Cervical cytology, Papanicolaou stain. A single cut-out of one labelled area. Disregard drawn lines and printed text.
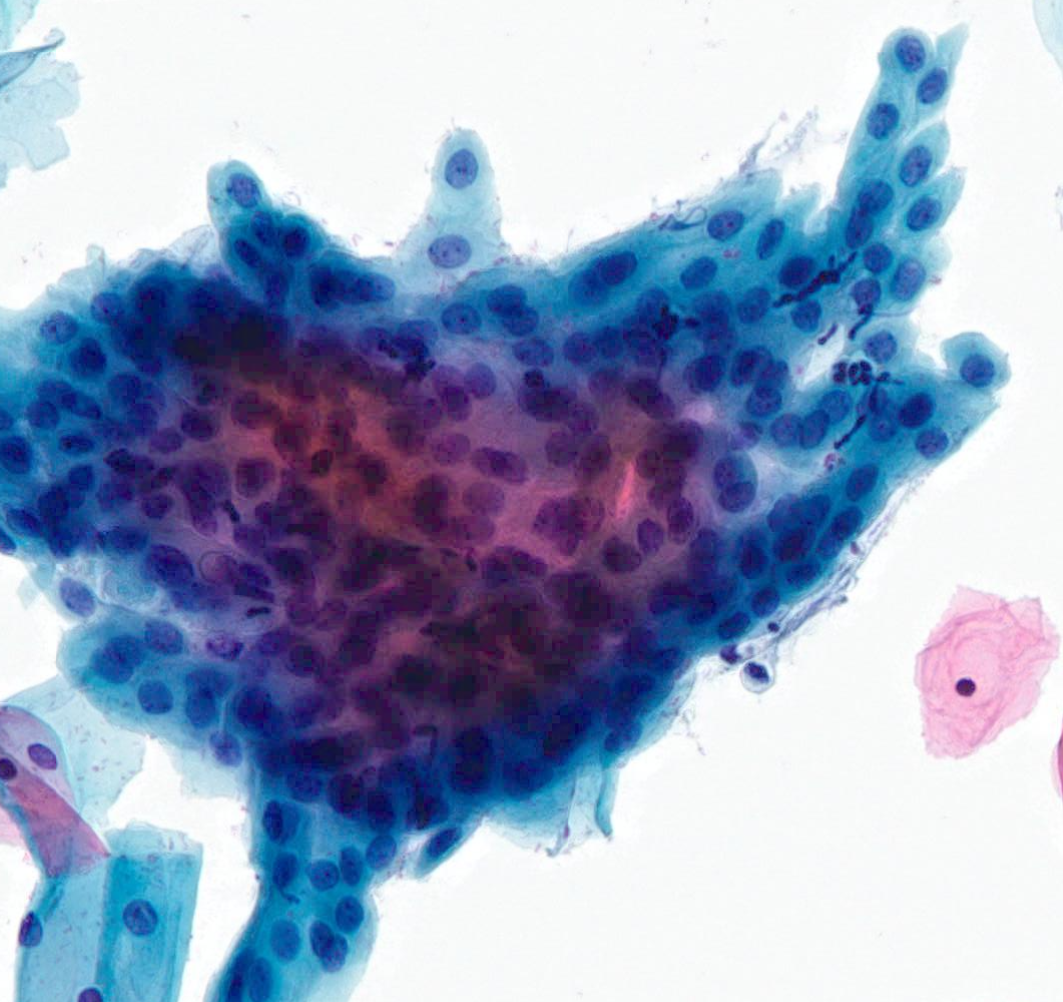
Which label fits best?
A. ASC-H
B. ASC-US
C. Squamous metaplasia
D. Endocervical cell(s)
C. Squamous metaplasia